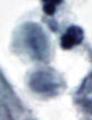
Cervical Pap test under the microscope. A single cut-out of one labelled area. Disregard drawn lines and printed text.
The finding here is Trichomonas vaginalis.